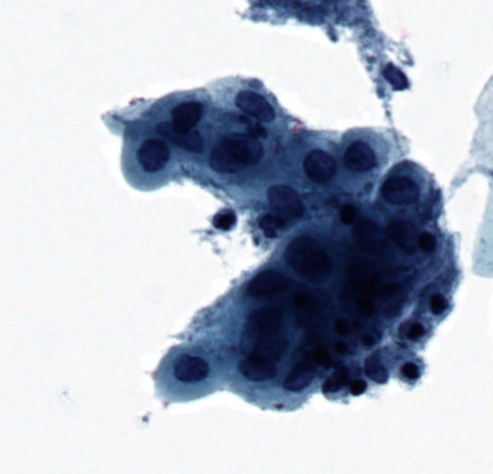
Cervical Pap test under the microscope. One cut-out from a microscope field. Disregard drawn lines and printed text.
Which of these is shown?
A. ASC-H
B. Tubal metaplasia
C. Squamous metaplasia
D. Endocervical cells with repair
C. Squamous metaplasia